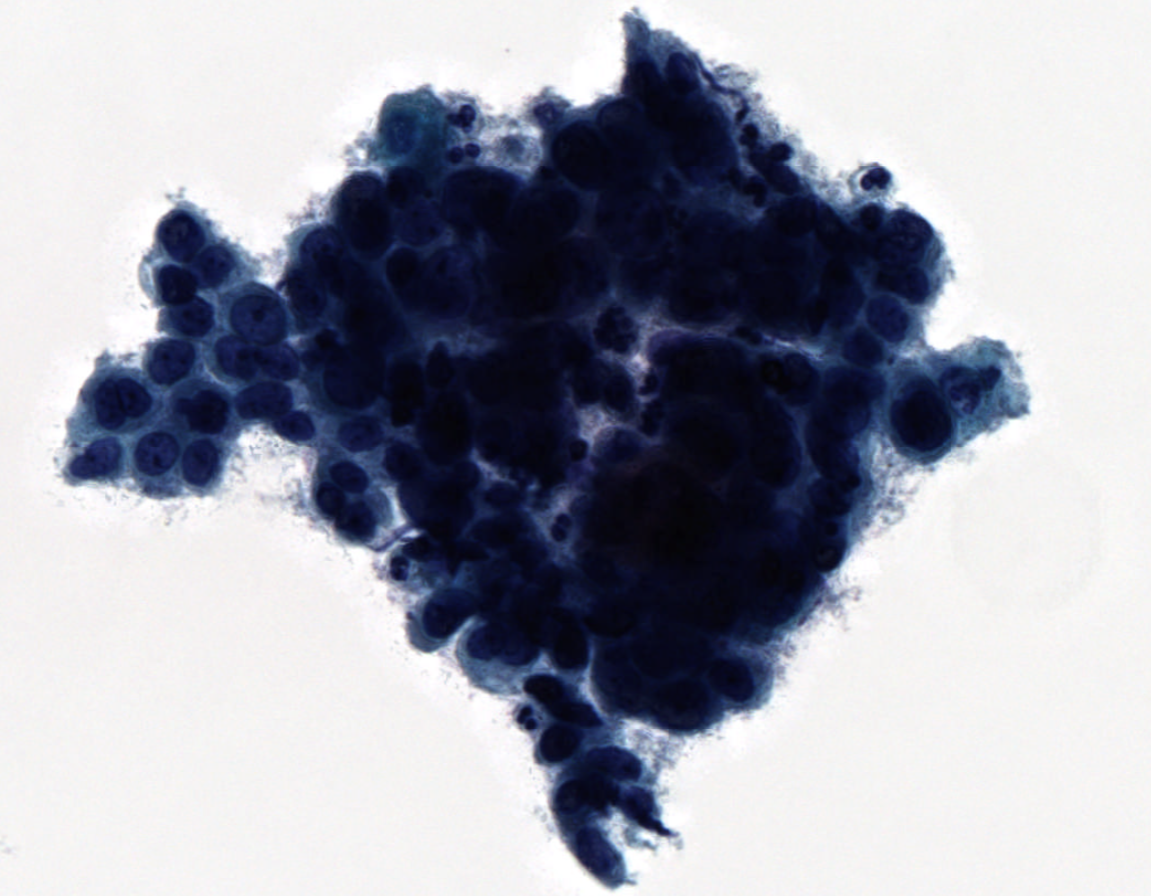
Cervical cytology, Papanicolaou stain.
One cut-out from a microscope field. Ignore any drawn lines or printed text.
Atypical squamous cells, cannot exclude HSIL (ASC-H).